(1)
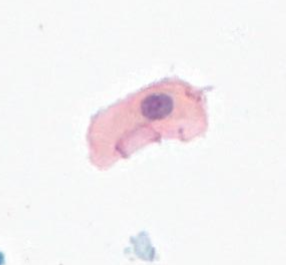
Papanicolaou-stained cervical cytology.
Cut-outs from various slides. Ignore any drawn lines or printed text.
{"finding": "keratotic change", "category": "non-neoplastic finding"}
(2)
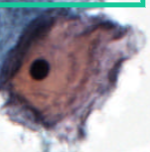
{"finding": "superficial squamous cell(s)", "category": "normal cellular component"}
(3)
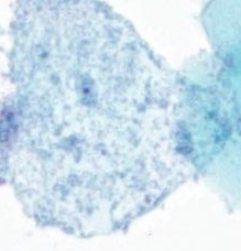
{"finding": "Gardnerella vaginalis", "category": "organism"}